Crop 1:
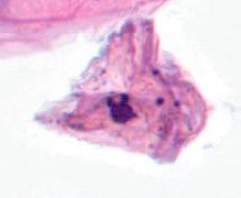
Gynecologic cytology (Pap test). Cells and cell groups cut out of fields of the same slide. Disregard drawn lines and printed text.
Superficial squamous cell(s).
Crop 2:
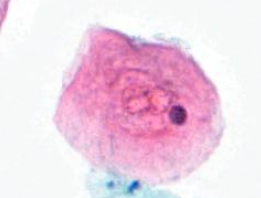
This shows superficial squamous cell(s).
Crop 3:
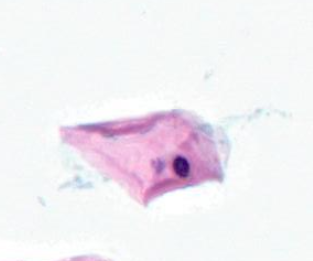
This shows superficial squamous cell(s).
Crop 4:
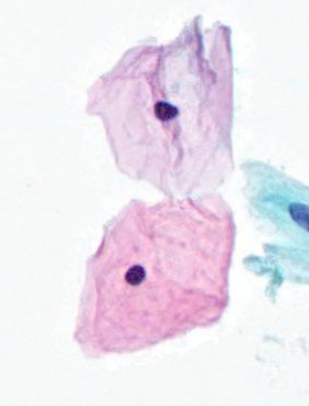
Interpretation: superficial squamous cell(s).
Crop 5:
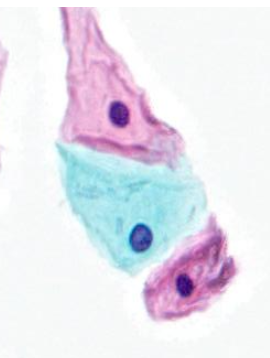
Seen here: intermediate squamous cell(s) (category: normal cellular component).
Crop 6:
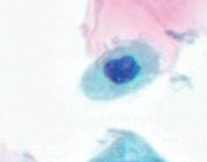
Interpretation: atypical squamous cells, cannot exclude HSIL (ASC-H).